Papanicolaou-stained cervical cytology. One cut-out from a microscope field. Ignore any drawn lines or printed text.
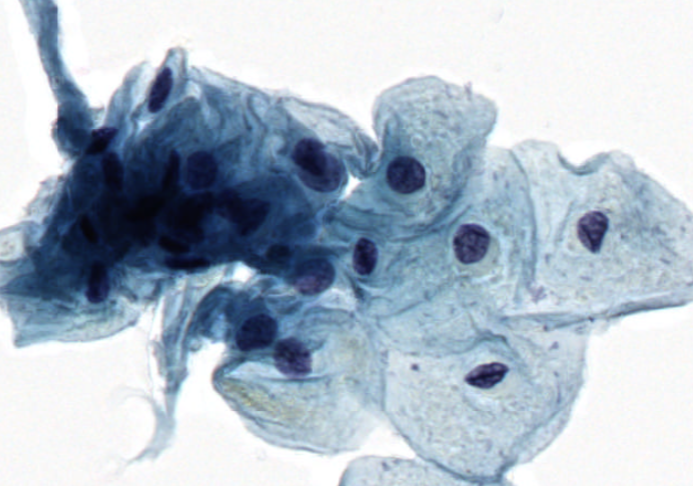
{"finding": "intermediate squamous cell(s)", "category": "normal cellular component"}